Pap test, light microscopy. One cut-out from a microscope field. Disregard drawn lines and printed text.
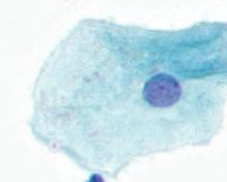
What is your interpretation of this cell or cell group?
This shows intermediate squamous cell(s).